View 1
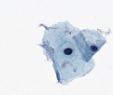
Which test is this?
Cervical Pap test under the microscope.
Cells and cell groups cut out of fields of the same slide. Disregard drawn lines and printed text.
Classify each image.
The finding here is intermediate squamous cell(s).
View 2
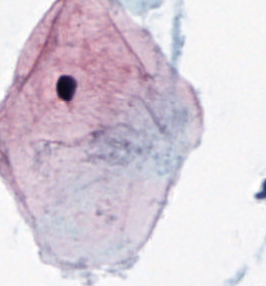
This shows superficial squamous cell(s).
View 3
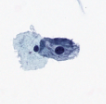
Intermediate squamous cell(s). Category: normal cellular component.
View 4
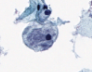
Gardnerella vaginalis. Category: organism.
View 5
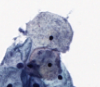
Read as Gardnerella vaginalis.
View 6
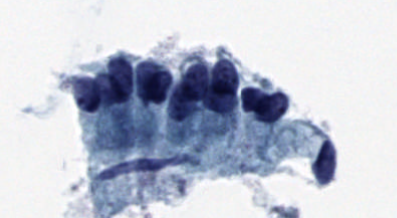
The finding here is endocervical cell(s).